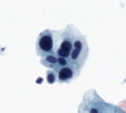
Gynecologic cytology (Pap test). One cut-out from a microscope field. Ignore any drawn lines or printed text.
Atypical squamous cells, cannot exclude HSIL (ASC-H). Category: epithelial cell abnormality, squamous.